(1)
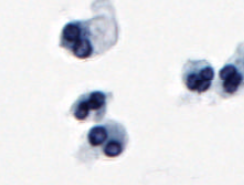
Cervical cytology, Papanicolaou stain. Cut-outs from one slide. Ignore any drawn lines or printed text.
{"finding": "neutrophil(s)"}
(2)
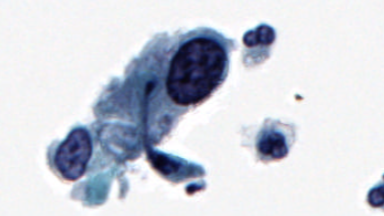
{"finding": "ASC-H", "category": "epithelial cell abnormality, squamous"}
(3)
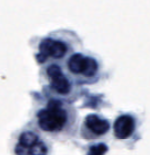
{"finding": "neutrophil(s)"}
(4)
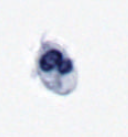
{"finding": "neutrophil(s)"}